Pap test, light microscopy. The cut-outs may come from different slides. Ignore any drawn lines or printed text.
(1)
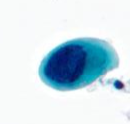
This shows atypical squamous cells, cannot exclude HSIL (ASC-H).
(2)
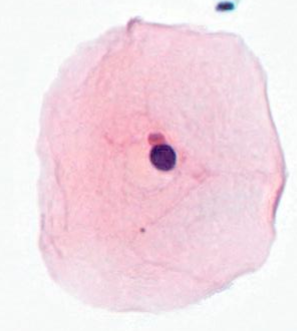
Superficial squamous cell(s). Category: normal cellular component.
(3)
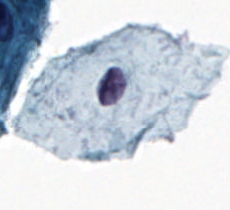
Read as intermediate squamous cell(s).
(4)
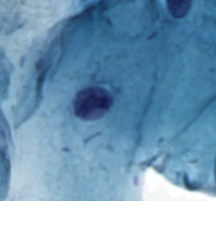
Intermediate squamous cell(s).
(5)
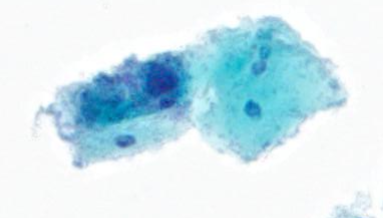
Read as superficial squamous cell(s).
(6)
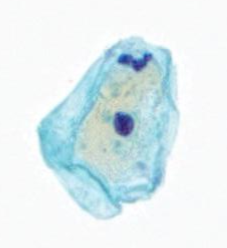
Seen here: intermediate squamous cell(s) (category: normal cellular component).
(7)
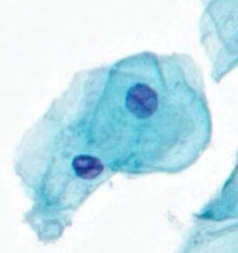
Intermediate squamous cell(s).
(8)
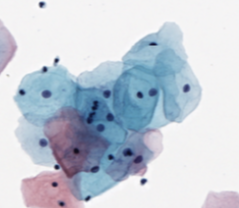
Read as intermediate squamous cell(s).